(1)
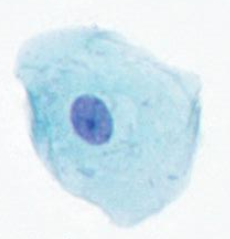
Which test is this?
Cervical cytology, Papanicolaou stain.
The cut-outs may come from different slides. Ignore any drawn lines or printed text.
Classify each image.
Read as intermediate squamous cell(s).
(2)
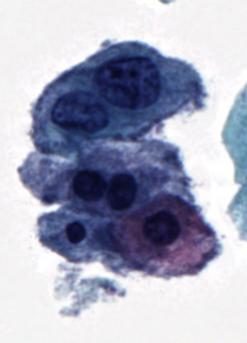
Interpretation: ASC-H.
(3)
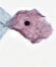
The finding here is superficial squamous cell(s).